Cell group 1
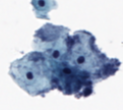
Papanicolaou-stained cervical cytology.
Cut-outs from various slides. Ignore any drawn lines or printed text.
This shows Gardnerella vaginalis (shift in flora suggestive of bacterial vaginosis).
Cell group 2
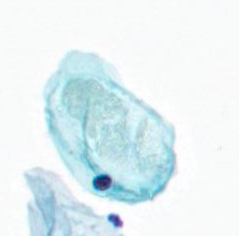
Superficial squamous cell(s). Category: normal cellular component.
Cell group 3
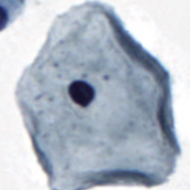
This shows superficial squamous cell(s).
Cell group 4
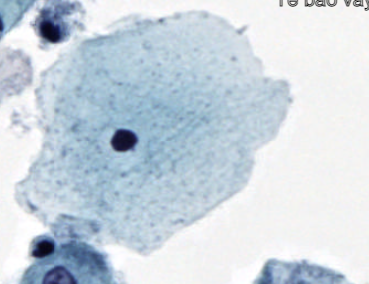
Seen here: superficial squamous cell(s) (category: normal cellular component).
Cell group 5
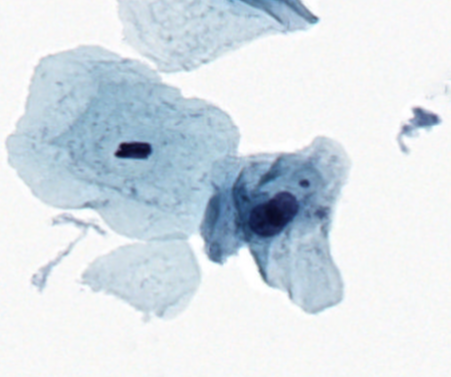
Atypical squamous cells of undetermined significance (ASC-US). Category: epithelial cell abnormality, squamous.
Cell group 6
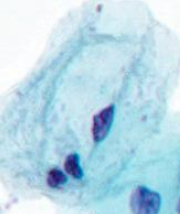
Superficial squamous cell(s).